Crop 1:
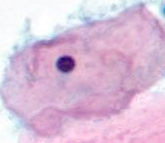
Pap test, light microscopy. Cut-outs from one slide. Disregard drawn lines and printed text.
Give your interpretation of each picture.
The finding here is superficial squamous cell(s).
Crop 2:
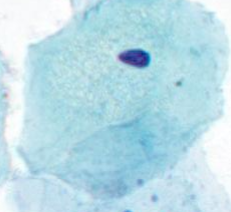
Seen here: superficial squamous cell(s) (category: normal cellular component).
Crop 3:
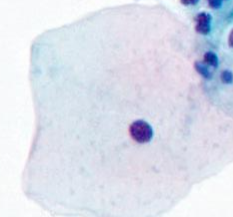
Interpretation: superficial squamous cell(s).
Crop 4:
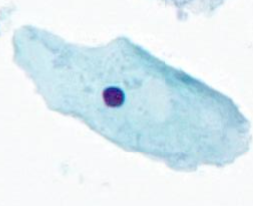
Superficial squamous cell(s). Category: normal cellular component.